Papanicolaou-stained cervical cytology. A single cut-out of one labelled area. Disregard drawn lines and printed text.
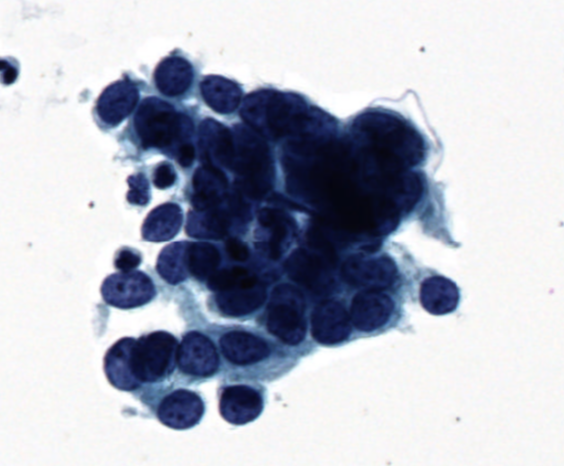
Finding: endocervical adenocarcinoma
Category: epithelial cell abnormality, glandular